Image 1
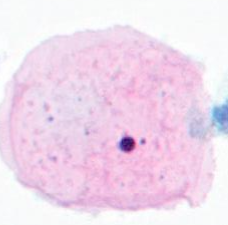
Gynecologic cytology (Pap test).
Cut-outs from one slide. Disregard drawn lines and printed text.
This shows superficial squamous cell(s).
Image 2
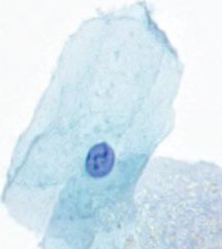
Intermediate squamous cell(s).
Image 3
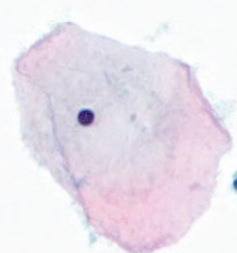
Interpretation: superficial squamous cell(s).
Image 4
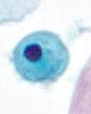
The finding here is squamous metaplasia.
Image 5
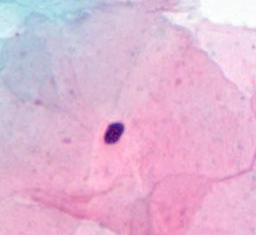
Superficial squamous cell(s).
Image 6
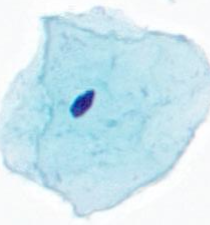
The finding here is superficial squamous cell(s).